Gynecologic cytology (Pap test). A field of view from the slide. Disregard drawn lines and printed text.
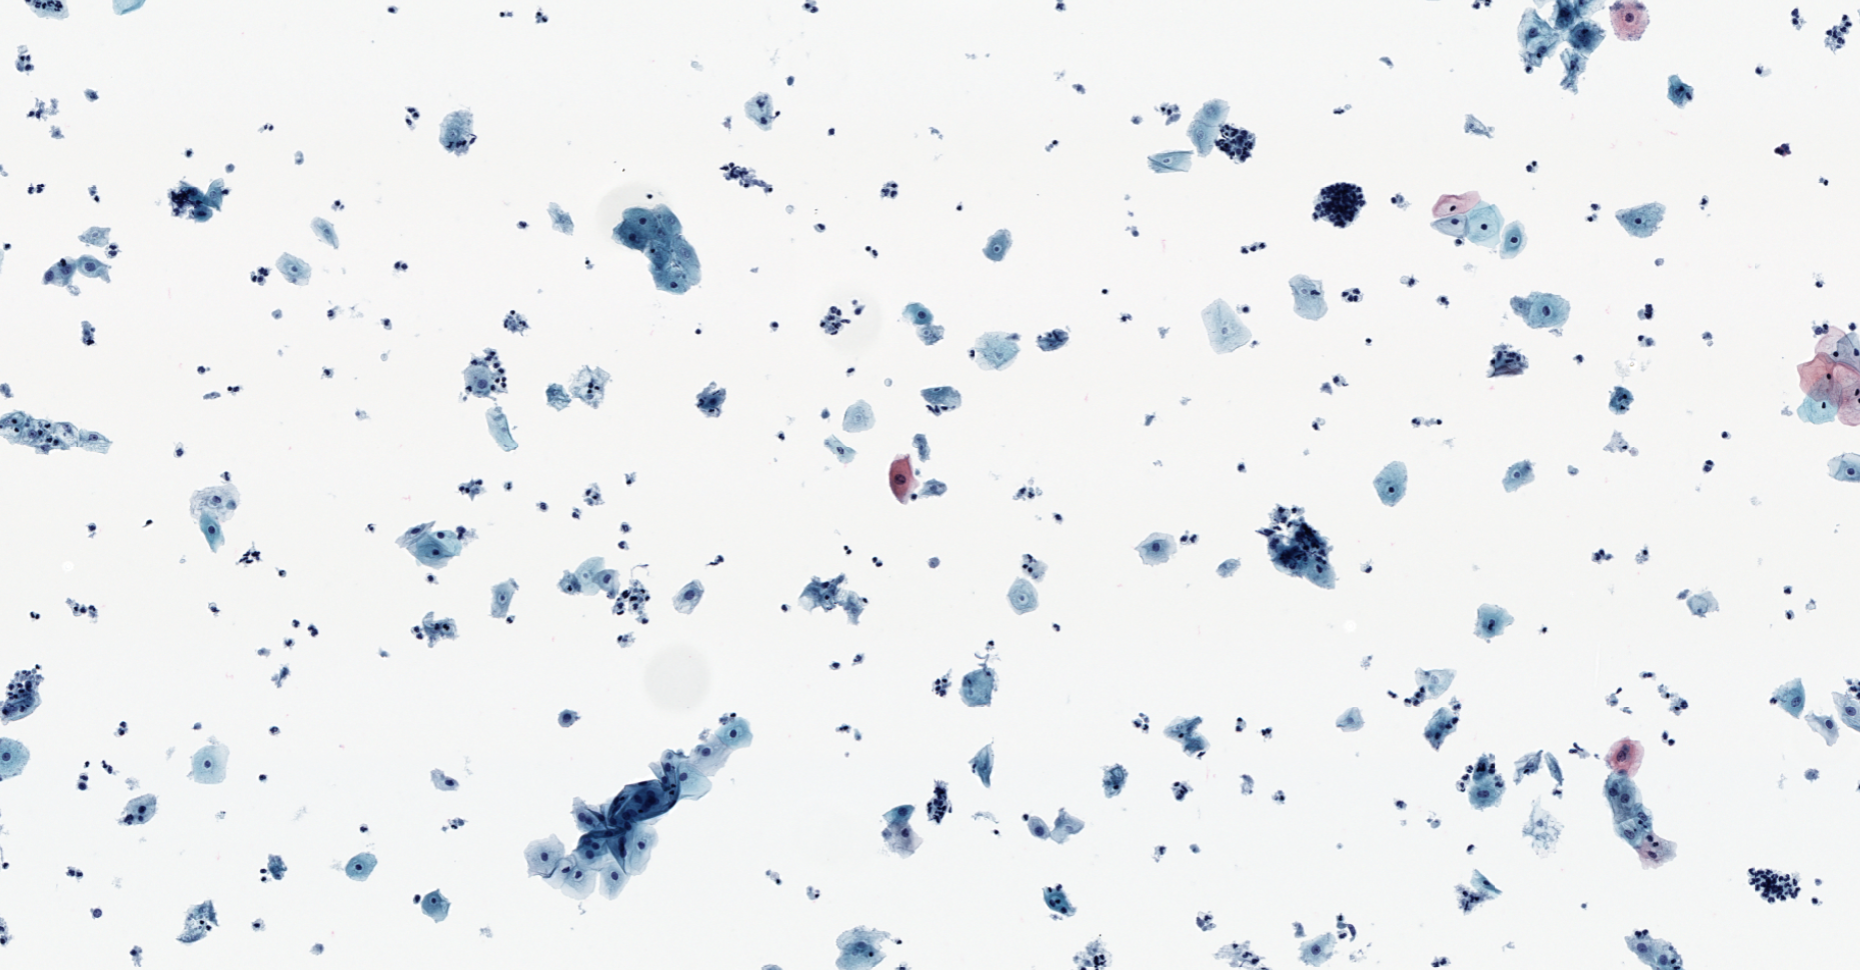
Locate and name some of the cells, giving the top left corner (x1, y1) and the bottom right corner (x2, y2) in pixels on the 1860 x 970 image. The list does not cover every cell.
- x1=874, y1=445, x2=944, y2=528: keratotic change
- x1=893, y1=292, x2=942, y2=336: intermediate squamous cell(s)